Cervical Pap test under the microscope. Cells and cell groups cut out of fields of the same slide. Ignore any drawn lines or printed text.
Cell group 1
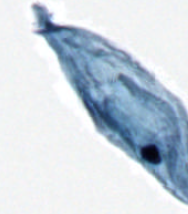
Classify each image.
The finding here is superficial squamous cell(s).
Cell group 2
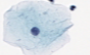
This shows intermediate squamous cell(s).
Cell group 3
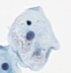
Interpretation: intermediate squamous cell(s).
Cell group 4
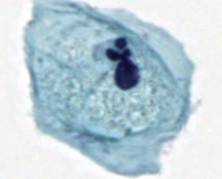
Read as superficial squamous cell(s).
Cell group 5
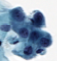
This shows ASC-US.
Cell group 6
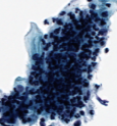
Read as polymorphonuclear neutrophil(s).